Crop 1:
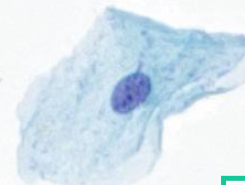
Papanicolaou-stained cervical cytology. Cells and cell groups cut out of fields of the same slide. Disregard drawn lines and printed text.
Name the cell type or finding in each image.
Interpretation: intermediate squamous cell(s).
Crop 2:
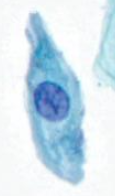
Read as squamous metaplasia.
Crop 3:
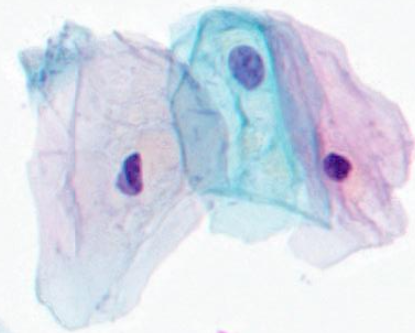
Read as intermediate squamous cell(s).
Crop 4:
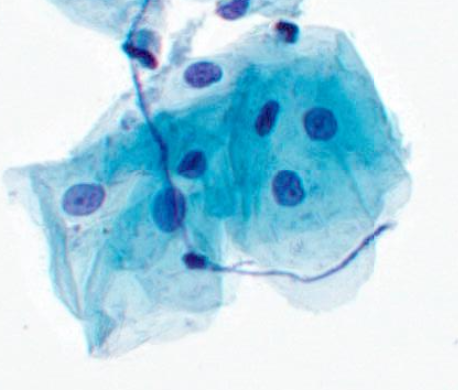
Intermediate squamous cell(s).
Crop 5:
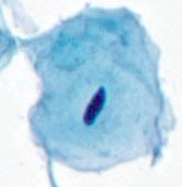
Superficial squamous cell(s).
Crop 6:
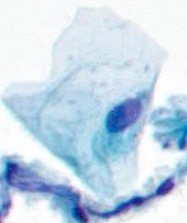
Read as intermediate squamous cell(s).
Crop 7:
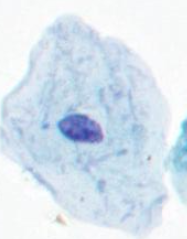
The finding here is intermediate squamous cell(s).
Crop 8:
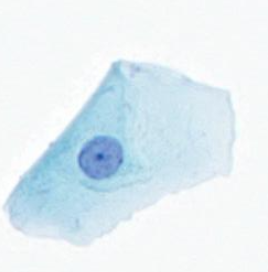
Interpretation: intermediate squamous cell(s).